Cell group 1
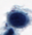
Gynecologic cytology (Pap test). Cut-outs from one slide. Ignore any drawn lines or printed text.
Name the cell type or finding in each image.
Seen here: ASC-H (category: epithelial cell abnormality, squamous).
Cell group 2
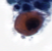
The finding here is ASC-H.
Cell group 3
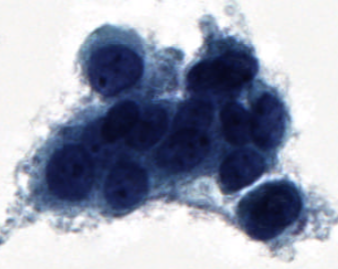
The finding here is ASC-H.
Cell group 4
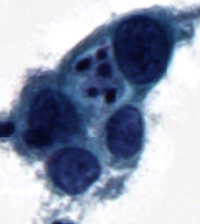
ASC-H. Category: epithelial cell abnormality, squamous.
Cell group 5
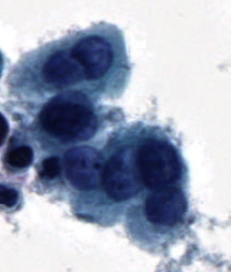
This shows ASC-H.
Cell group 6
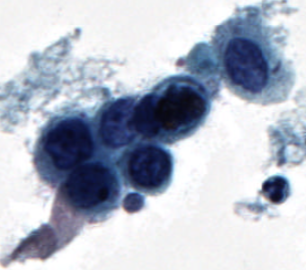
ASC-H.